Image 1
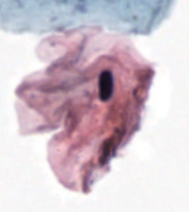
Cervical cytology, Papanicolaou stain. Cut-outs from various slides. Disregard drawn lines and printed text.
Superficial squamous cell(s).
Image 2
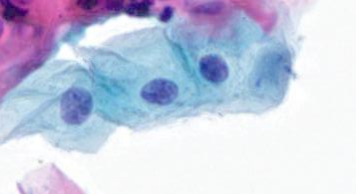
Intermediate squamous cell(s). Category: normal cellular component.
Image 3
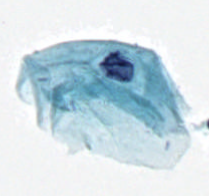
This shows intermediate squamous cell(s).
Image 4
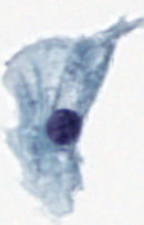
Interpretation: intermediate squamous cell(s).